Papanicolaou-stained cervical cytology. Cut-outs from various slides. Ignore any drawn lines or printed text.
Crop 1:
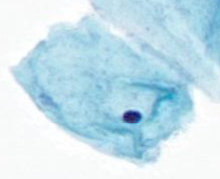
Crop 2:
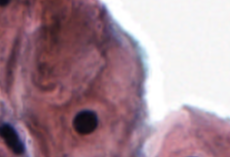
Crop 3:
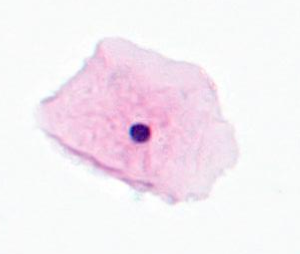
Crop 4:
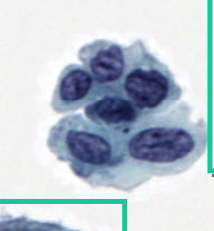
Crop 1: intermediate squamous cell(s)
Crop 2: superficial squamous cell(s)
Crop 3: superficial squamous cell(s)
Crop 4: HSIL